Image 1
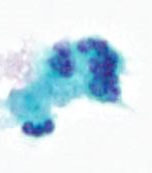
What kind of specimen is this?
Papanicolaou-stained cervical cytology.
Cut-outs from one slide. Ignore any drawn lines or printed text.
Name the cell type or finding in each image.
Polymorphonuclear neutrophil(s).
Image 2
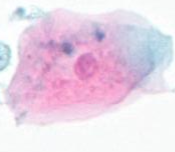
Intermediate squamous cell(s).
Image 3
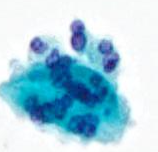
Read as polymorphonuclear neutrophil(s).